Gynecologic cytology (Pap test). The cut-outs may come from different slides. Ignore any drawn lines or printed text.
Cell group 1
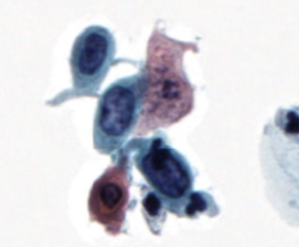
High-grade squamous intraepithelial lesion (HSIL). Category: epithelial cell abnormality, squamous.
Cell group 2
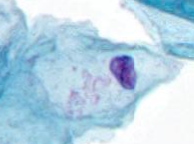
Atypical squamous cells of undetermined significance (ASC-US).
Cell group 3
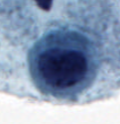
Squamous metaplasia. Category: non-neoplastic finding.